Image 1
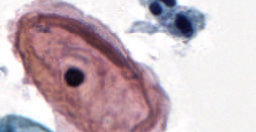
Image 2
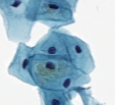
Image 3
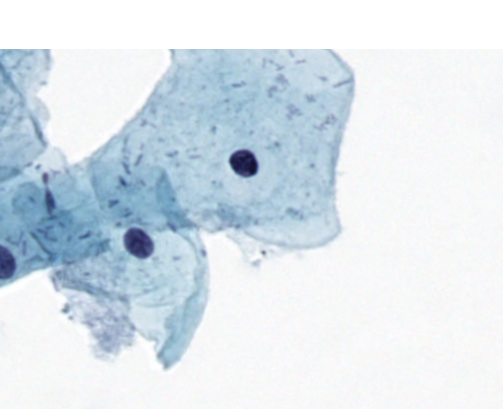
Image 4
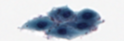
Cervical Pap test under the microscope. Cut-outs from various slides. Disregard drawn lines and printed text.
Image 1: superficial squamous cell(s)
Image 2: intermediate squamous cell(s)
Image 3: intermediate squamous cell(s)
Image 4: squamous metaplasia